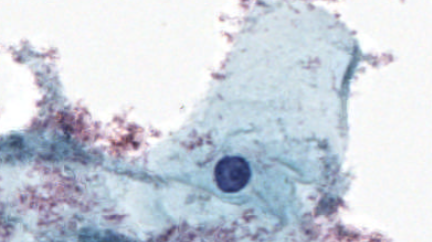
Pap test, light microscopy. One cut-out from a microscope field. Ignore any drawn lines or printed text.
Read as intermediate squamous cell(s).